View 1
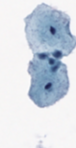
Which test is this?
Papanicolaou-stained cervical cytology.
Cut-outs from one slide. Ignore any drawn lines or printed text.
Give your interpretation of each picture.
Read as intermediate squamous cell(s).
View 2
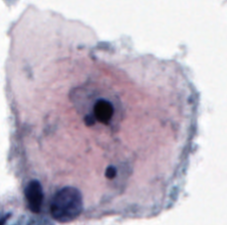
Interpretation: superficial squamous cell(s).
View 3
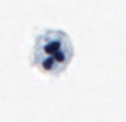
This shows polymorphonuclear neutrophil(s).